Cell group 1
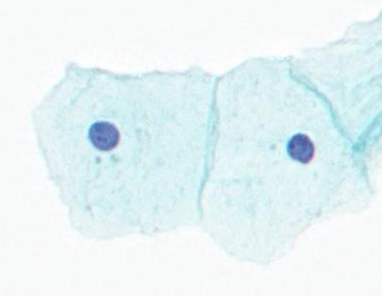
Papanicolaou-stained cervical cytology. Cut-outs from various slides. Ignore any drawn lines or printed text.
The finding here is intermediate squamous cell(s).
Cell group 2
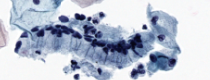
Endocervical glandular cell(s). Category: normal cellular component.
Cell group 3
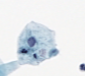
Interpretation: intermediate squamous cell(s).
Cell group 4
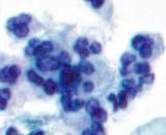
This shows polymorphonuclear neutrophil(s).
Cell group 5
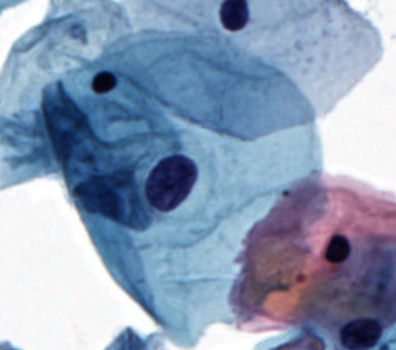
Intermediate squamous cell(s).